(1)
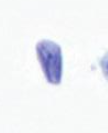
Papanicolaou-stained cervical cytology.
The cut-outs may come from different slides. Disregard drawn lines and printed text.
The finding here is lymphocyte(s).
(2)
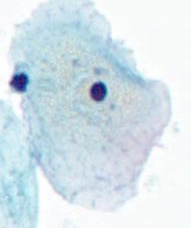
Seen here: superficial squamous cell(s) (category: normal cellular component).
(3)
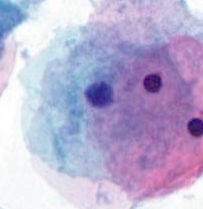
This shows superficial squamous cell(s).
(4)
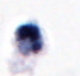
The finding here is polymorphonuclear neutrophil(s).